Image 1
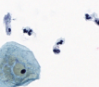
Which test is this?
Gynecologic cytology (Pap test).
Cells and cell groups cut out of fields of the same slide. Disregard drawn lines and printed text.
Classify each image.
This shows polymorphonuclear neutrophil(s).
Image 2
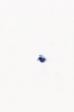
The finding here is polymorphonuclear neutrophil(s).
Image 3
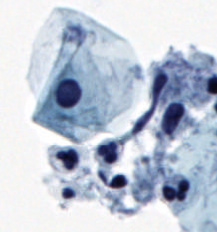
Read as intermediate squamous cell(s).
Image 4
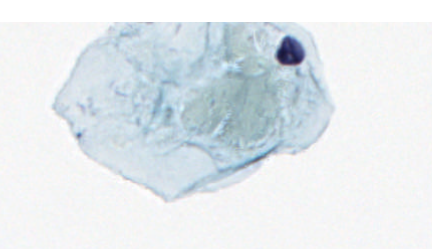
This shows intermediate squamous cell(s).
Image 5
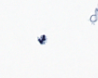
Read as polymorphonuclear neutrophil(s).